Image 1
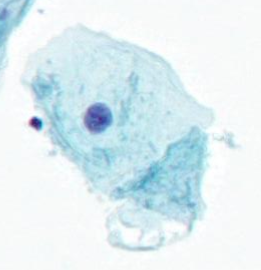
Cervical cytology, Papanicolaou stain.
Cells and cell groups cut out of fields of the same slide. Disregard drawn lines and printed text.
{"finding": "intermediate squamous cell(s)", "category": "normal cellular component"}
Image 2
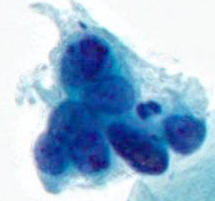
{"finding": "atypical glandular cells, favor neoplastic", "category": "epithelial cell abnormality, glandular"}